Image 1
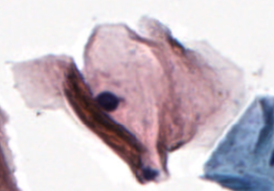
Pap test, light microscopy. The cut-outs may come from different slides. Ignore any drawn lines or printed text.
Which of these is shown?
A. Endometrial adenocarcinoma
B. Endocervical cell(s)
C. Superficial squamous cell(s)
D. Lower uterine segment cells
C. Superficial squamous cell(s)
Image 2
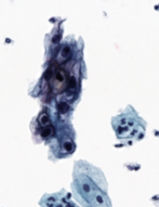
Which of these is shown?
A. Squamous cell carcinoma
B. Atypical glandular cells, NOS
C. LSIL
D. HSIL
C. LSIL
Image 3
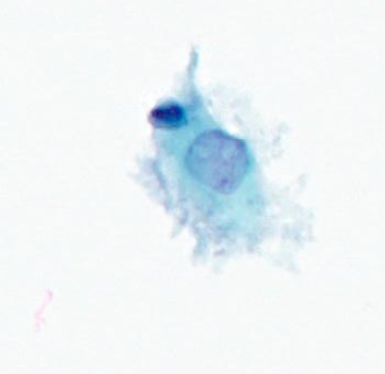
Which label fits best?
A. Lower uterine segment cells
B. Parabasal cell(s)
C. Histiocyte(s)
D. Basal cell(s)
B. Parabasal cell(s)